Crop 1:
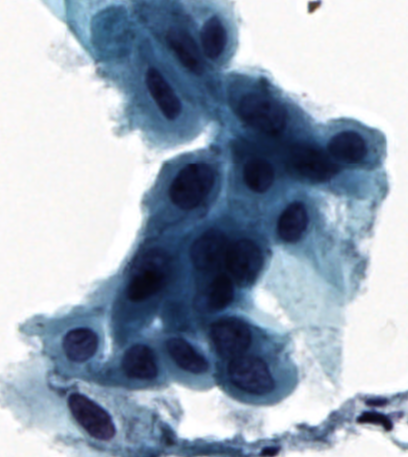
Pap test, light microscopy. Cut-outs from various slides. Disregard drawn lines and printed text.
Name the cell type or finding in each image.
Interpretation: ASC-H.
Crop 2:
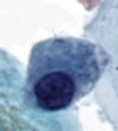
ASC-H. Category: epithelial cell abnormality, squamous.
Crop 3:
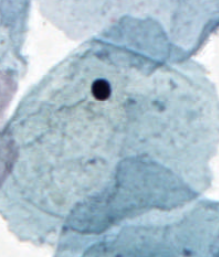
Seen here: superficial squamous cell(s) (category: normal cellular component).
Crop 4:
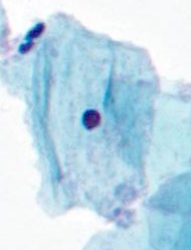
Seen here: superficial squamous cell(s) (category: normal cellular component).
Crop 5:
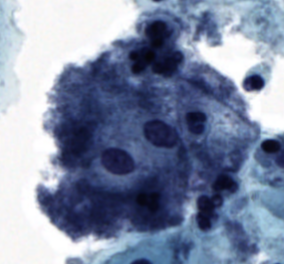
The finding here is shift in flora suggestive of bacterial vaginosis.
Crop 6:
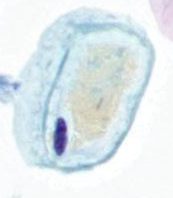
Superficial squamous cell(s).
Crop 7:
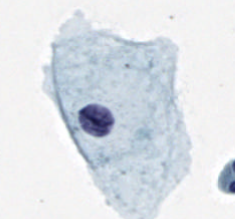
Intermediate squamous cell(s). Category: normal cellular component.
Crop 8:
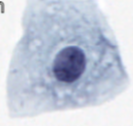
Interpretation: intermediate squamous cell(s).